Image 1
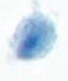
Cervical cytology, Papanicolaou stain.
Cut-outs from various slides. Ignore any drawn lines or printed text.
Seen here: Trichomonas vaginalis (category: organism).
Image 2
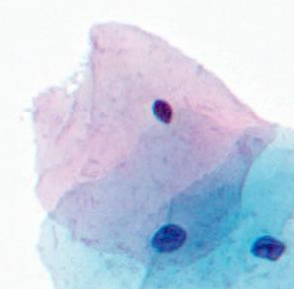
Superficial squamous cell(s). Category: normal cellular component.
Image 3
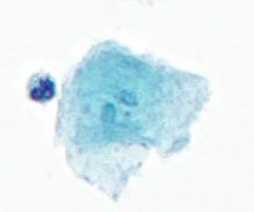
Superficial squamous cell(s).
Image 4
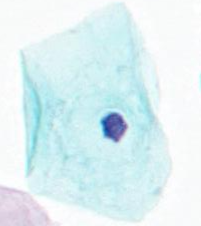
Read as superficial squamous cell(s).
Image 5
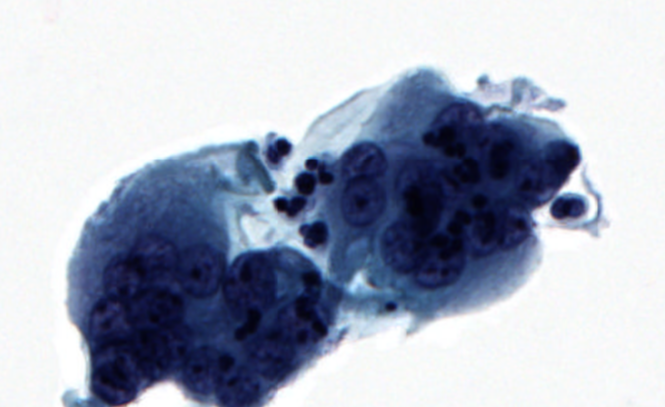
Histiocyte(s).
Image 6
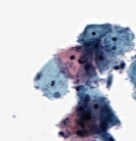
The finding here is shift in flora suggestive of bacterial vaginosis.
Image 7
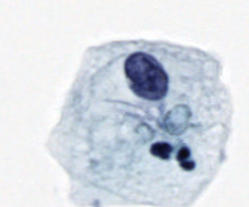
Intermediate squamous cell(s). Category: normal cellular component.
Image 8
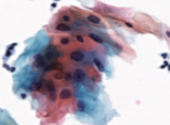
Read as LSIL.